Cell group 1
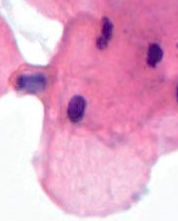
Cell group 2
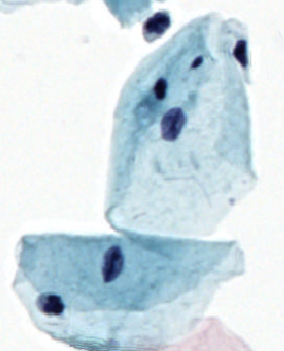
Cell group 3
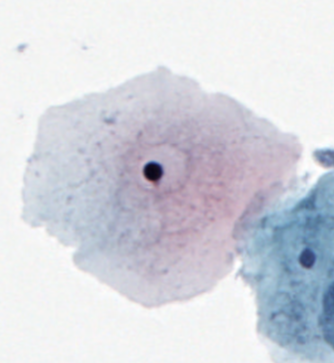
Cervical Pap test under the microscope.
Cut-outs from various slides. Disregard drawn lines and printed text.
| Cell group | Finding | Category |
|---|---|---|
| 1 | superficial squamous cell(s) | normal cellular component |
| 2 | intermediate squamous cell(s) | normal cellular component |
| 3 | superficial squamous cell(s) | normal cellular component |